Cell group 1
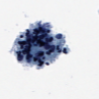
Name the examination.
Papanicolaou-stained cervical cytology.
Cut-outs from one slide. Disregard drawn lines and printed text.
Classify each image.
The finding here is polymorphonuclear neutrophil(s).
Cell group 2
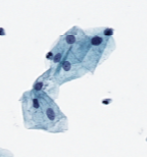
Read as intermediate squamous cell(s).
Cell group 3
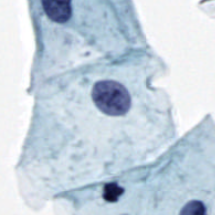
Read as intermediate squamous cell(s).
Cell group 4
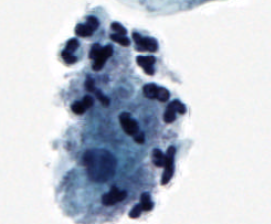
Read as polymorphonuclear neutrophil(s).